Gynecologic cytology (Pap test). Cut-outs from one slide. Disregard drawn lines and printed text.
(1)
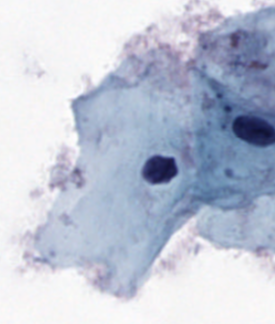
Finding: intermediate squamous cell(s)
Category: normal cellular component
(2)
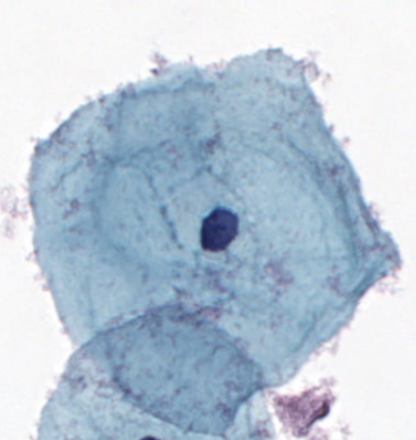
Finding: intermediate squamous cell(s)
Category: normal cellular component
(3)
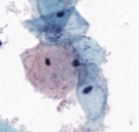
Finding: superficial squamous cell(s)
Category: normal cellular component
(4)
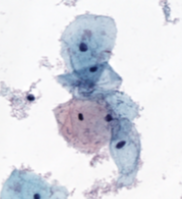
Finding: intermediate squamous cell(s)
Category: normal cellular component
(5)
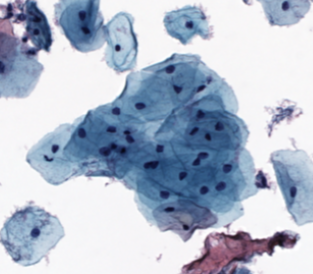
Finding: intermediate squamous cell(s)
Category: normal cellular component